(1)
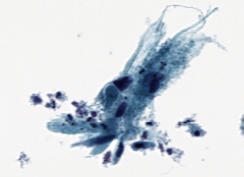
Gynecologic cytology (Pap test).
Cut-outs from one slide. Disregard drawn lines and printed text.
Read as squamous cell carcinoma.
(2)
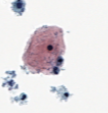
Seen here: superficial squamous cell(s) (category: normal cellular component).
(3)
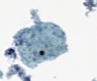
The finding here is superficial squamous cell(s).
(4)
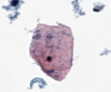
Read as superficial squamous cell(s).
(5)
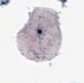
This shows superficial squamous cell(s).